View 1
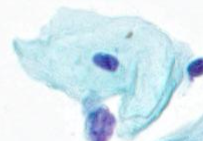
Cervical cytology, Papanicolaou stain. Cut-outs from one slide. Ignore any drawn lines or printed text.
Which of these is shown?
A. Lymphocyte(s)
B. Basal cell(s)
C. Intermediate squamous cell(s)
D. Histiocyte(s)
C. Intermediate squamous cell(s)
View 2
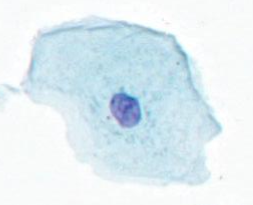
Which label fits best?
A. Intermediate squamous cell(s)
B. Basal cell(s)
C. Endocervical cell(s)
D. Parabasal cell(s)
A. Intermediate squamous cell(s)